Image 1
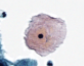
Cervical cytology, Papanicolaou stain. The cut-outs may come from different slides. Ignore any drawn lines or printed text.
This shows superficial squamous cell(s).
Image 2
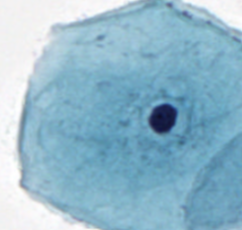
Superficial squamous cell(s). Category: normal cellular component.
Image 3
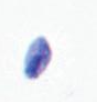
Lymphocyte(s).
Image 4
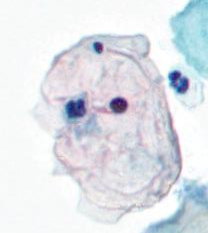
Interpretation: superficial squamous cell(s).
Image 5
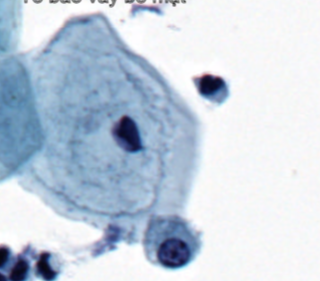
Superficial squamous cell(s). Category: normal cellular component.
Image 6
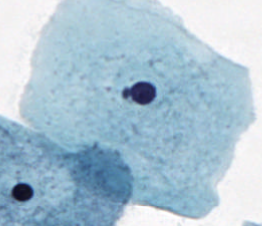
Superficial squamous cell(s). Category: normal cellular component.